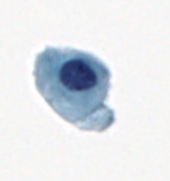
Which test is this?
Papanicolaou-stained cervical cytology.
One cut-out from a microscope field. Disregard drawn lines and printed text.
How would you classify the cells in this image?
Read as squamous metaplasia.